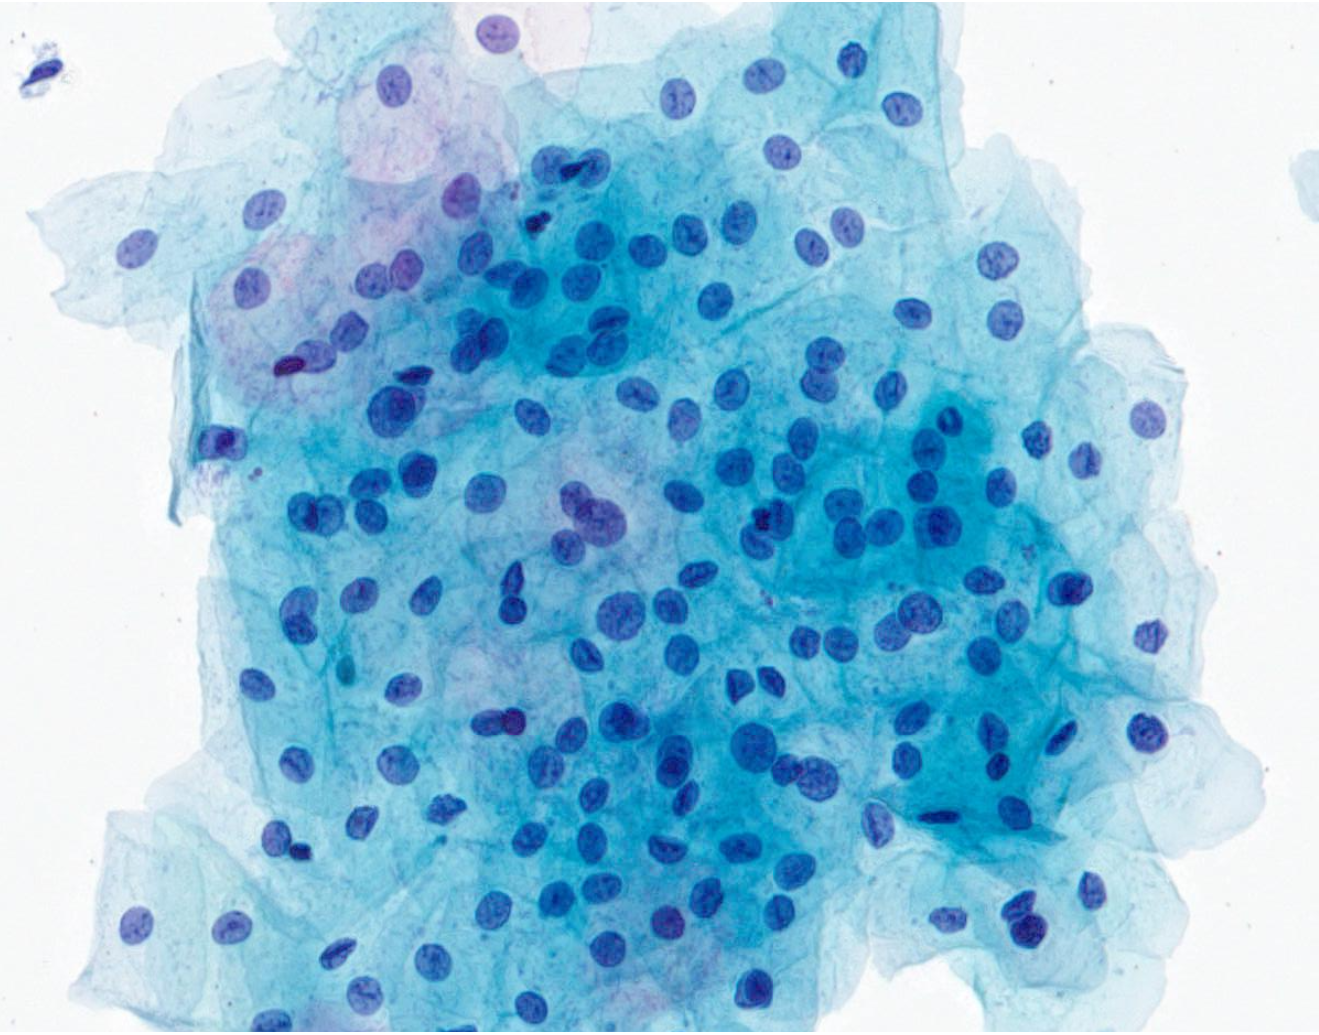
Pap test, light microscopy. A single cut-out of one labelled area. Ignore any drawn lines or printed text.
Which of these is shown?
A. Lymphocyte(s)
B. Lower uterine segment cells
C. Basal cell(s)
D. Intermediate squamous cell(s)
D. Intermediate squamous cell(s)